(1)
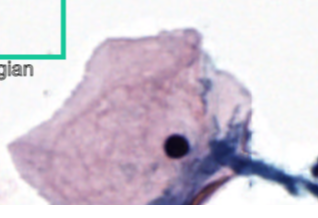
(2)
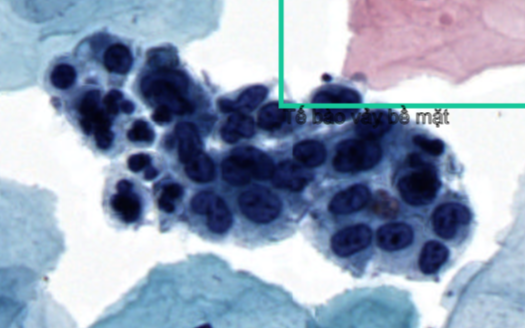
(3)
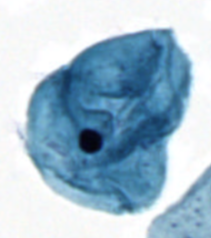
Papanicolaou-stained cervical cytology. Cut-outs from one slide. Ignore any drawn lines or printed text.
Image 1: superficial squamous cell(s)
Image 2: squamous metaplasia
Image 3: superficial squamous cell(s)